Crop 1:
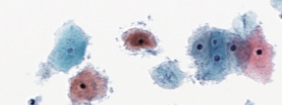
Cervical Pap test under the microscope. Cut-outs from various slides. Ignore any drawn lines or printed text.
Finding: shift in flora suggestive of bacterial vaginosis
Category: organism
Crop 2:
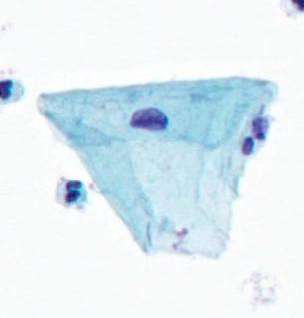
Finding: intermediate squamous cell(s)
Category: normal cellular component
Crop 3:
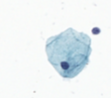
Finding: intermediate squamous cell(s)
Category: normal cellular component
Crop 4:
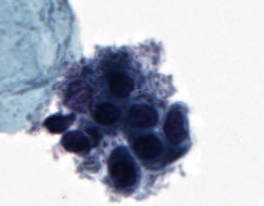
Finding: high-grade squamous intraepithelial lesion (HSIL)
Category: epithelial cell abnormality, squamous
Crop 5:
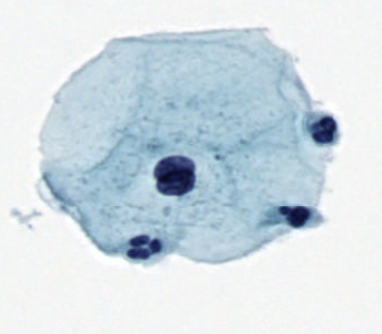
Finding: intermediate squamous cell(s)
Category: normal cellular component